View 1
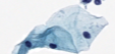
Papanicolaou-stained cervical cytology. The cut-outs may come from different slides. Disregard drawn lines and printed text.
Seen here: superficial squamous cell(s) (category: normal cellular component).
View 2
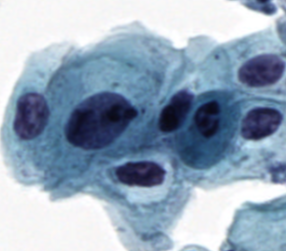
Read as low-grade squamous intraepithelial lesion (LSIL).
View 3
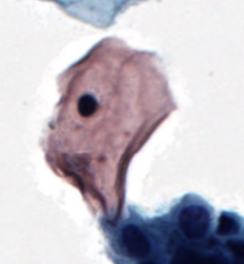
Interpretation: superficial squamous cell(s).
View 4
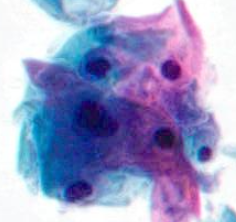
Superficial squamous cell(s).
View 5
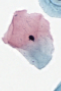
This shows superficial squamous cell(s).